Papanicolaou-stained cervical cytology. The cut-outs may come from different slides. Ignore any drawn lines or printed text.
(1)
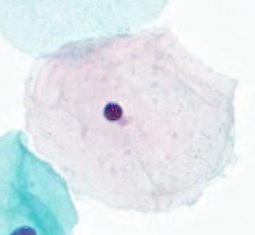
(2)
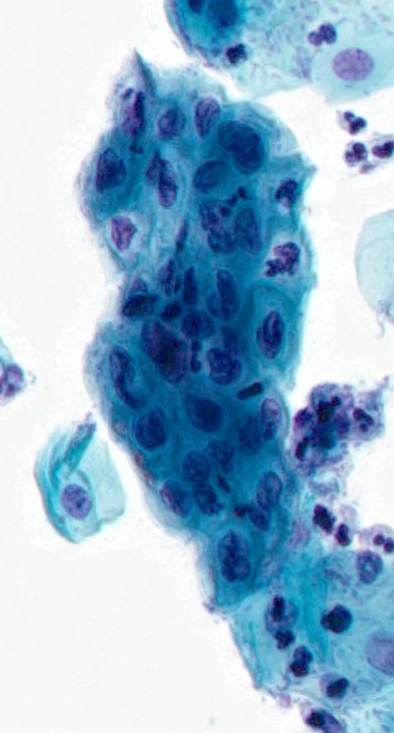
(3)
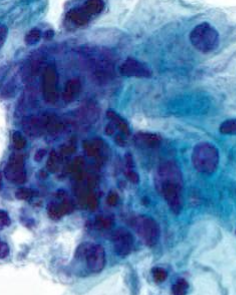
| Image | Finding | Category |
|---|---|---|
| 1 | superficial squamous cell(s) | normal cellular component |
| 2 | squamous metaplasia | non-neoplastic finding |
| 3 | squamous metaplasia | non-neoplastic finding |